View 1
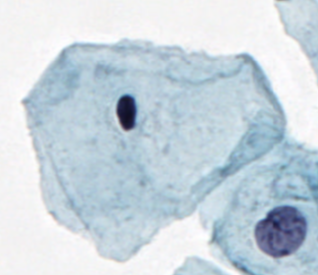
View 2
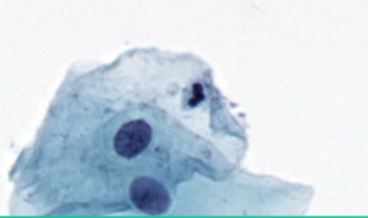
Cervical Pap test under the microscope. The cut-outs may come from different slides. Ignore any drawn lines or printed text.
View 1: superficial squamous cell(s)
View 2: intermediate squamous cell(s)